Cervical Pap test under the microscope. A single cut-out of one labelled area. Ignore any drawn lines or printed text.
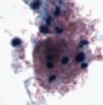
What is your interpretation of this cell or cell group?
Gardnerella vaginalis (shift in flora suggestive of bacterial vaginosis). Category: organism.